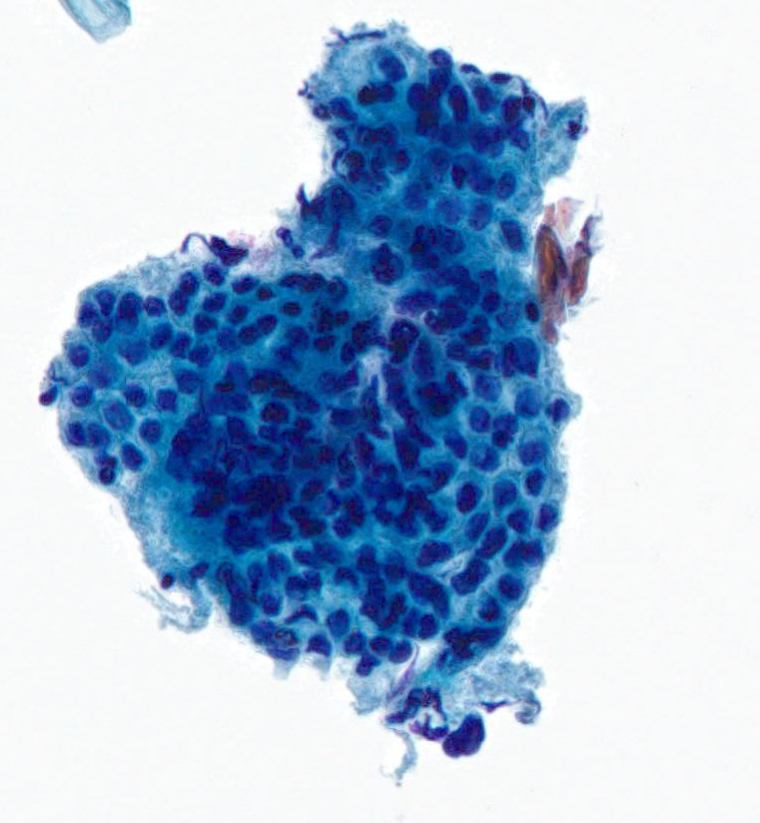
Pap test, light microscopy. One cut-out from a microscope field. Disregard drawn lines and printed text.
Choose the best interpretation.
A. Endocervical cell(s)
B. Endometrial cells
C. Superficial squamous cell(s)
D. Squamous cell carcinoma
A. Endocervical cell(s)